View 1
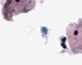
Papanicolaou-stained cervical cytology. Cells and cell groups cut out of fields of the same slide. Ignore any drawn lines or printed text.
Read as Trichomonas vaginalis.
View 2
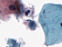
Trichomonas vaginalis. Category: organism.
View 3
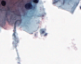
Read as Trichomonas vaginalis.